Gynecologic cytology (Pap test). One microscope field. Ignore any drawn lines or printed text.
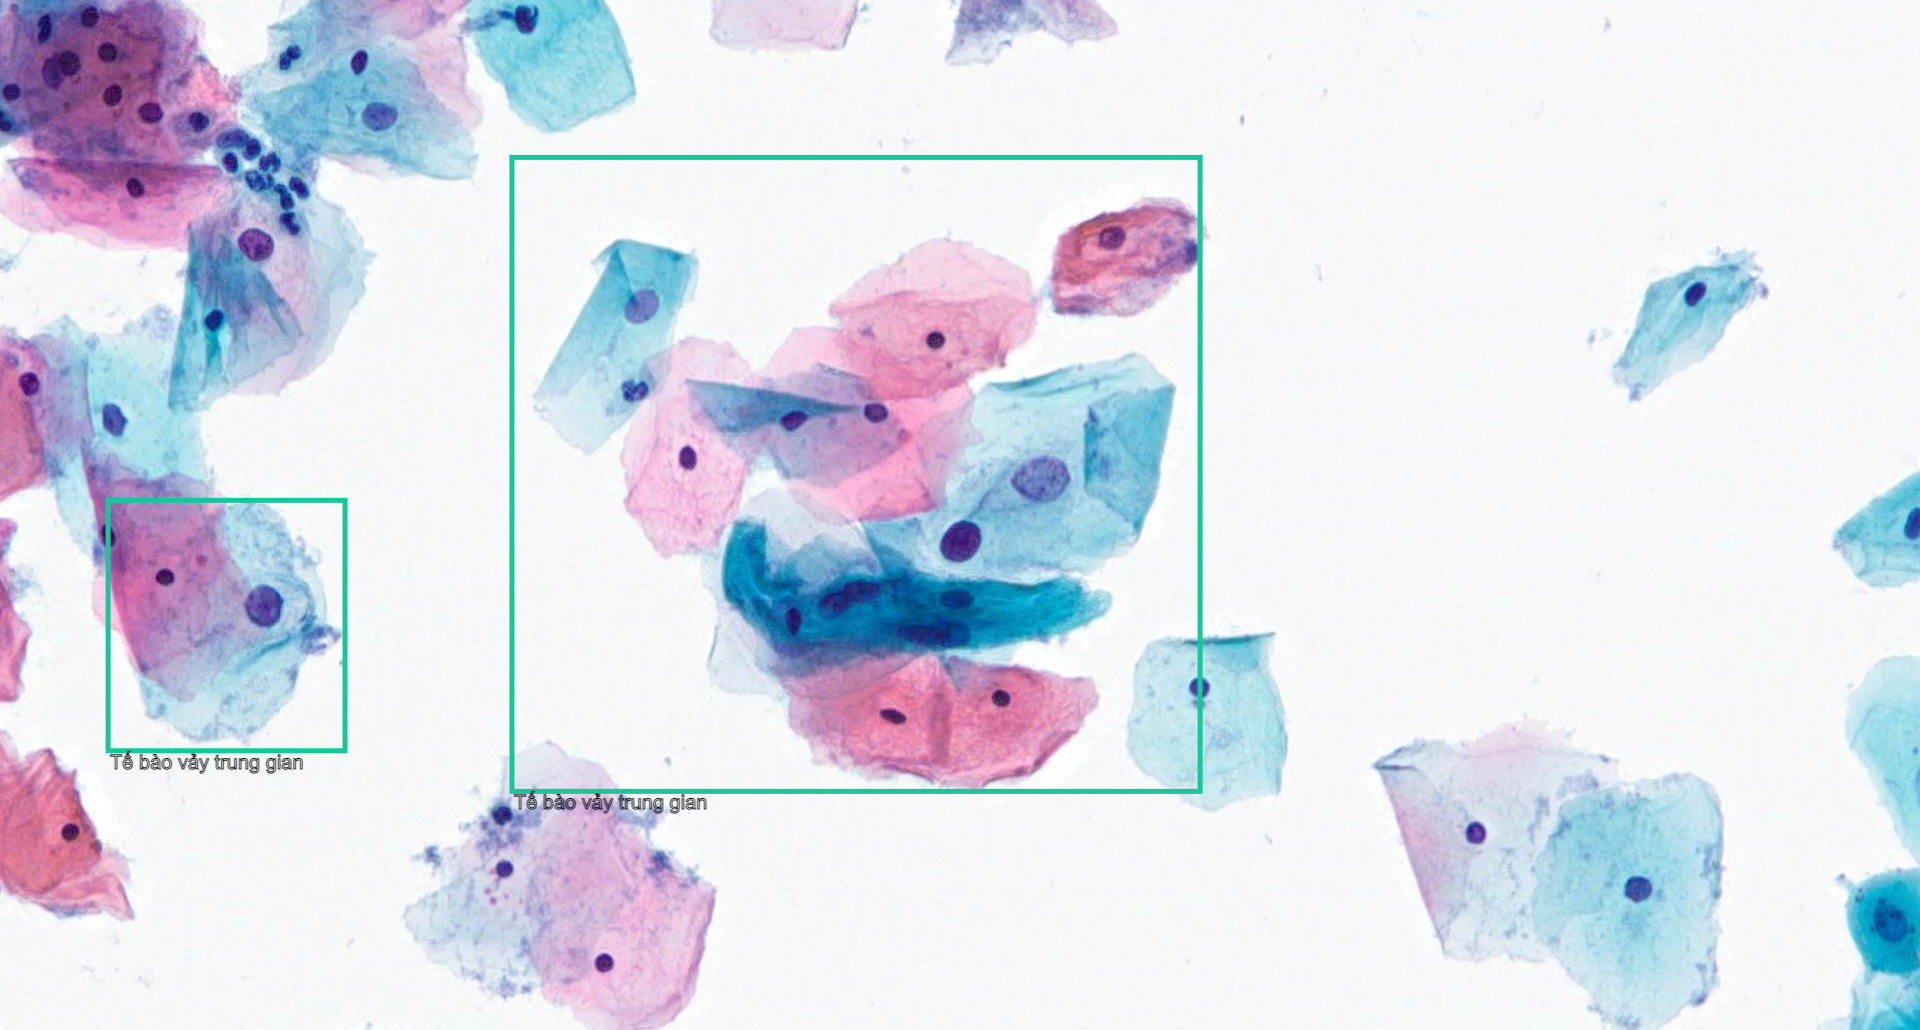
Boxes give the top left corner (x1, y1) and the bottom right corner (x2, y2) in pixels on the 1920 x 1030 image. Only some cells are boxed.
Superficial squamous cell(s) at x1=1586, y1=209, x2=1787, y2=410